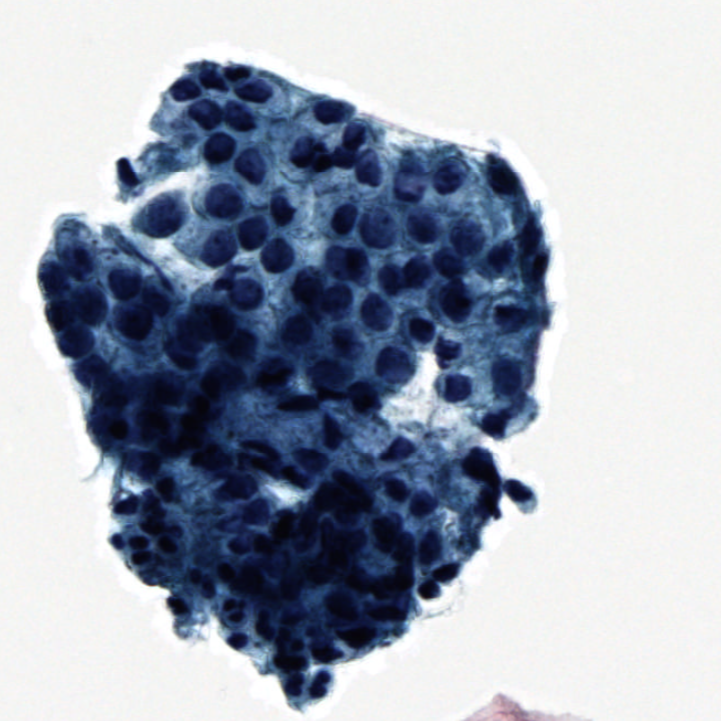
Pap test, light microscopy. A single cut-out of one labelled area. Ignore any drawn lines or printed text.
This shows endometrial cells.